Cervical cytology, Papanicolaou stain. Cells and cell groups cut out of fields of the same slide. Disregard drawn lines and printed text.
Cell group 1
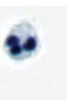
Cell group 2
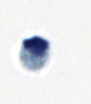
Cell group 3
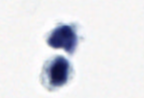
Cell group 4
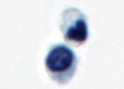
Cell group 1: polymorphonuclear neutrophil(s)
Cell group 2: polymorphonuclear neutrophil(s)
Cell group 3: polymorphonuclear neutrophil(s)
Cell group 4: polymorphonuclear neutrophil(s)